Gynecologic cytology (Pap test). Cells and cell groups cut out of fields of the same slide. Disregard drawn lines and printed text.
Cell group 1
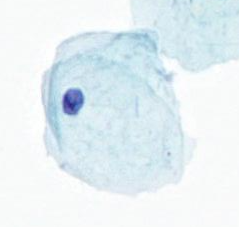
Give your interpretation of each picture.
This shows intermediate squamous cell(s).
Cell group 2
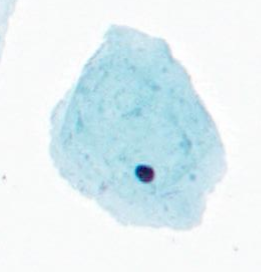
Interpretation: superficial squamous cell(s).
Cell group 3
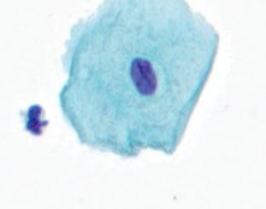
Interpretation: intermediate squamous cell(s).
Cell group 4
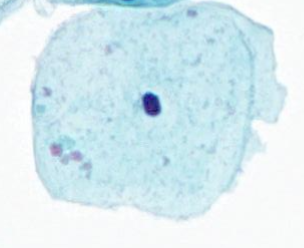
The finding here is superficial squamous cell(s).